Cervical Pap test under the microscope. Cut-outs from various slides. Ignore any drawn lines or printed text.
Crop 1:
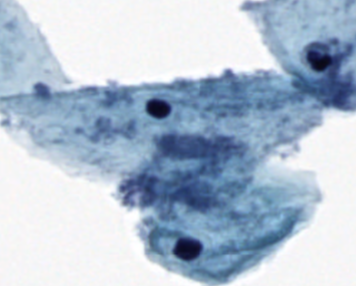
Finding: Gardnerella vaginalis
Category: organism
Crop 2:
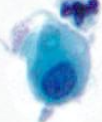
Finding: atypical squamous cells, cannot exclude HSIL (ASC-H)
Category: epithelial cell abnormality, squamous
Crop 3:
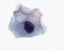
Finding: atypical squamous cells of undetermined significance (ASC-US)
Category: epithelial cell abnormality, squamous
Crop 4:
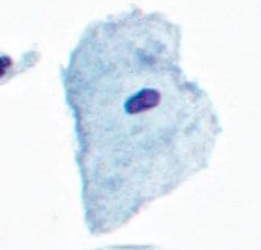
Finding: superficial squamous cell(s)
Category: normal cellular component
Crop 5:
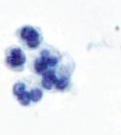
Finding: polymorphonuclear neutrophil(s)
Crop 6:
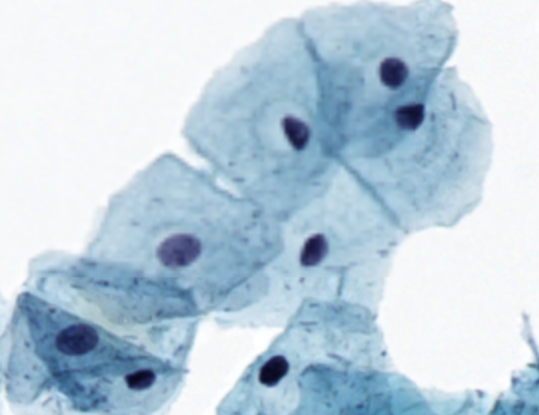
Finding: intermediate squamous cell(s)
Category: normal cellular component
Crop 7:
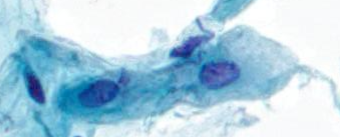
Finding: squamous metaplasia
Category: non-neoplastic finding
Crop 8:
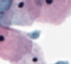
Finding: Trichomonas vaginalis
Category: organism